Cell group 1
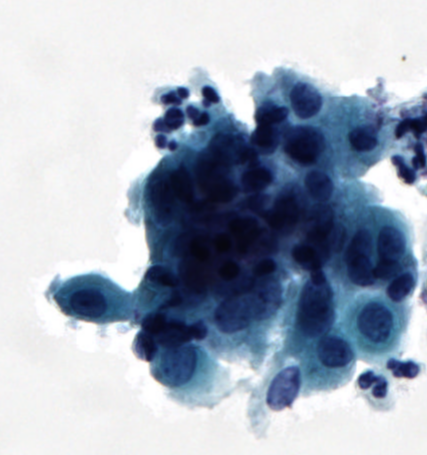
Cervical cytology, Papanicolaou stain.
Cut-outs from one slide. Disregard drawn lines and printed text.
Finding: squamous metaplasia
Category: non-neoplastic finding
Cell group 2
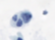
Finding: histiocyte(s)
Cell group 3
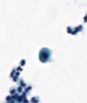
Finding: squamous metaplasia
Category: non-neoplastic finding
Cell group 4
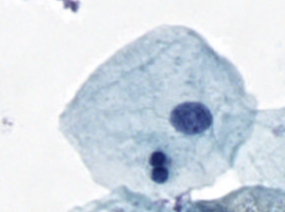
Finding: intermediate squamous cell(s)
Category: normal cellular component
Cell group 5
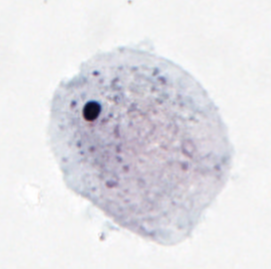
Finding: superficial squamous cell(s)
Category: normal cellular component
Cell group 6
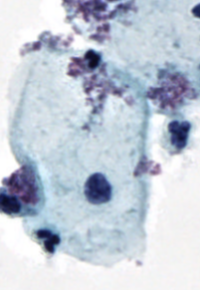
Finding: intermediate squamous cell(s)
Category: normal cellular component